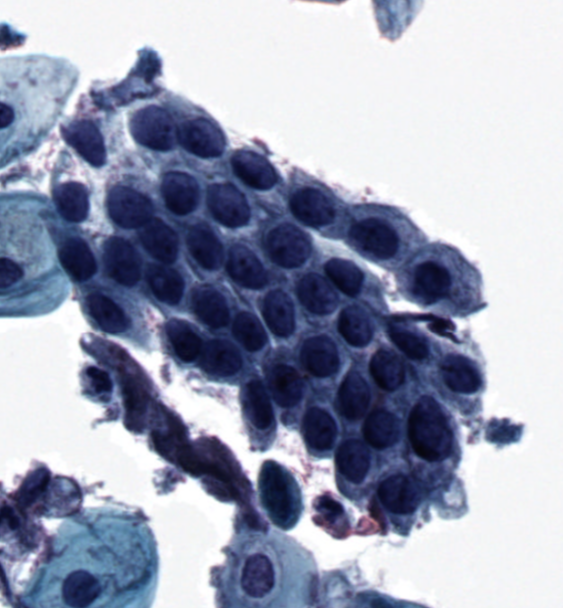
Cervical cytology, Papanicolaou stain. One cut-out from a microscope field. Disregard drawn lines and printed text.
Seen here: atypical endocervical cells, favor neoplastic (category: epithelial cell abnormality, glandular).